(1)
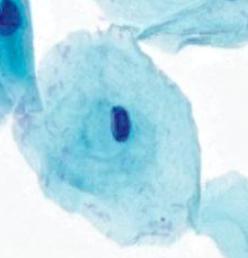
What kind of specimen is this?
Papanicolaou-stained cervical cytology.
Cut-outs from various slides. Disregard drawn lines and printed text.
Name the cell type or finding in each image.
The finding here is superficial squamous cell(s).
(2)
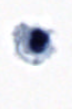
The finding here is neutrophil(s).
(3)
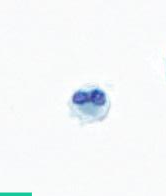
This shows neutrophil(s).
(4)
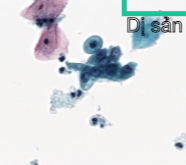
Seen here: squamous metaplasia (category: non-neoplastic finding).
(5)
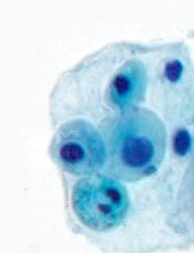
Squamous metaplasia. Category: non-neoplastic finding.
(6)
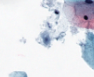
Interpretation: Trichomonas vaginalis.